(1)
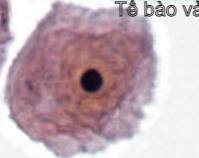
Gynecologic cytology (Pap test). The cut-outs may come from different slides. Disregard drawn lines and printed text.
{"finding": "superficial squamous cell(s)", "category": "normal cellular component"}
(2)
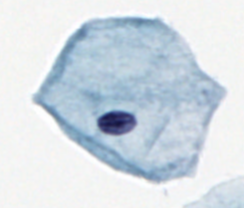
{"finding": "intermediate squamous cell(s)", "category": "normal cellular component"}